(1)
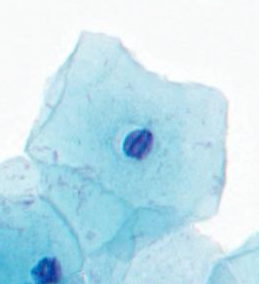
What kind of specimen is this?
Papanicolaou-stained cervical cytology.
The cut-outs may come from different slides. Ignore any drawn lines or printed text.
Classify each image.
Intermediate squamous cell(s).
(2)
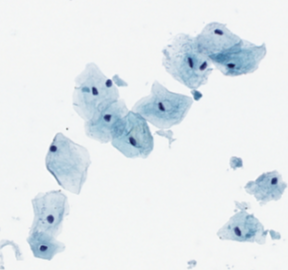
Superficial squamous cell(s).
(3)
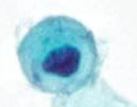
ASC-H.
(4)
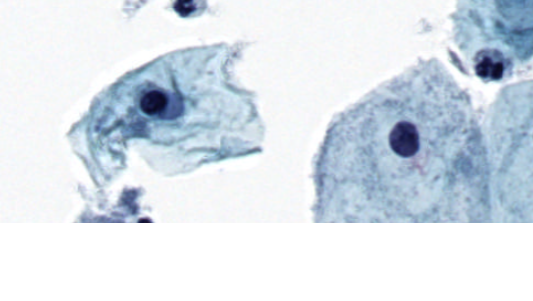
Read as intermediate squamous cell(s).
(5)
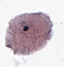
Seen here: superficial squamous cell(s) (category: normal cellular component).